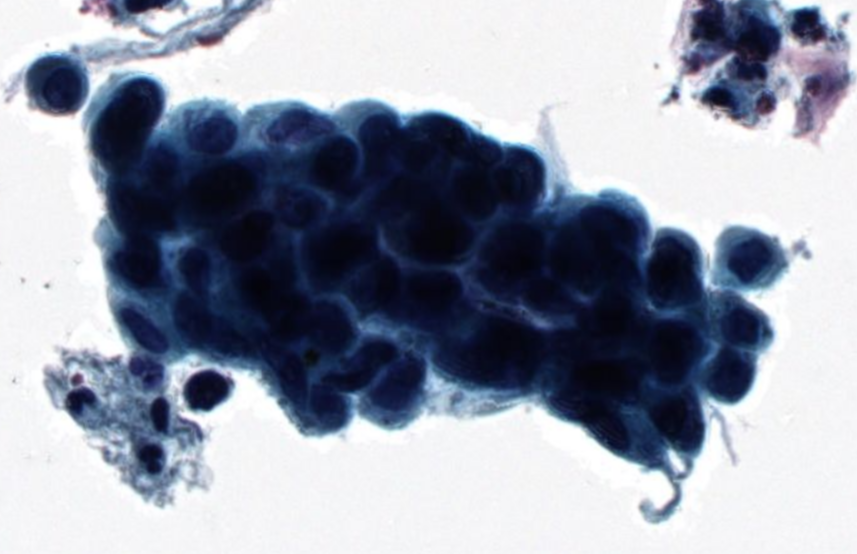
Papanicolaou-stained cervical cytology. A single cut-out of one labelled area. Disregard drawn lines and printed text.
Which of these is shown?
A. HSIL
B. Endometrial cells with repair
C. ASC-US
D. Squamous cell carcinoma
D. Squamous cell carcinoma